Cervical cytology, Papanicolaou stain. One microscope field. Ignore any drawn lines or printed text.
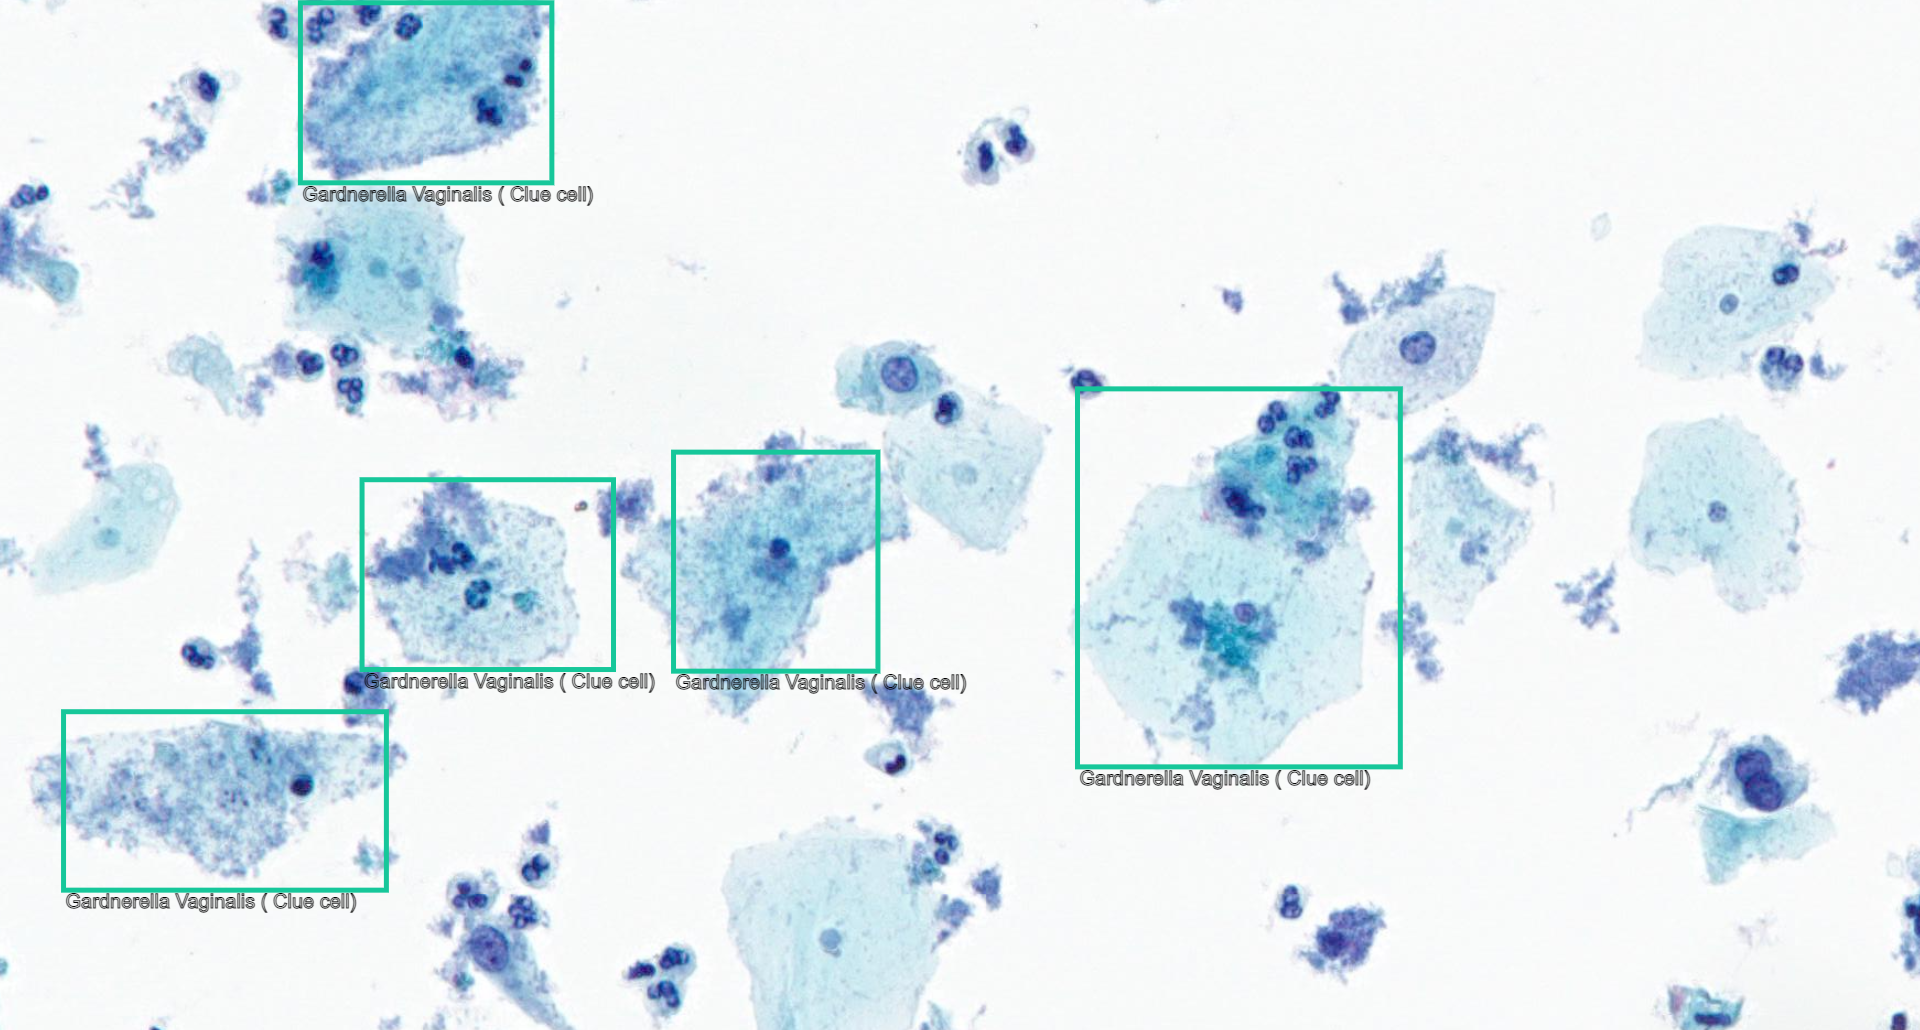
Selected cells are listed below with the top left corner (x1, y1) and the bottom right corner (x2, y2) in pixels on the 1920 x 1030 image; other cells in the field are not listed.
1. Gardnerella vaginalis: x1=64, y1=712, x2=386, y2=890
2. Gardnerella vaginalis: x1=300, y1=3, x2=552, y2=183
3. Gardnerella vaginalis: x1=362, y1=480, x2=614, y2=670
4. Gardnerella vaginalis: x1=674, y1=452, x2=878, y2=671
5. Gardnerella vaginalis: x1=1077, y1=389, x2=1400, y2=767